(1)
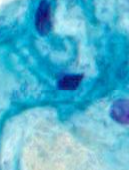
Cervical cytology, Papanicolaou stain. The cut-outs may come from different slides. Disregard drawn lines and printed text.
Finding: superficial squamous cell(s)
Category: normal cellular component
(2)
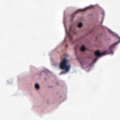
Finding: superficial squamous cell(s)
Category: normal cellular component
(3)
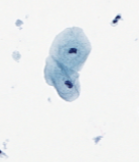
Finding: intermediate squamous cell(s)
Category: normal cellular component
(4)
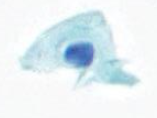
Finding: squamous metaplasia
Category: non-neoplastic finding
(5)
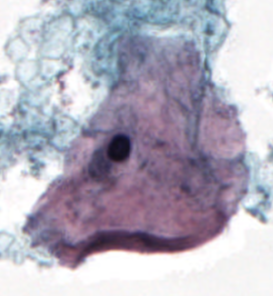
Finding: superficial squamous cell(s)
Category: normal cellular component